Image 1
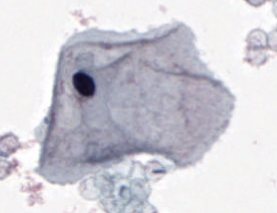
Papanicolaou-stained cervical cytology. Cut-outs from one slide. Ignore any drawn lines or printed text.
The finding here is superficial squamous cell(s).
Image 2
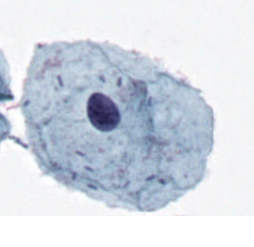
Interpretation: intermediate squamous cell(s).
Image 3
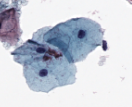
The finding here is intermediate squamous cell(s).
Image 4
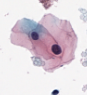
Seen here: superficial squamous cell(s) (category: normal cellular component).
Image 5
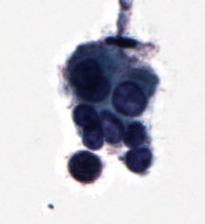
Read as atypical endocervical cells, NOS.
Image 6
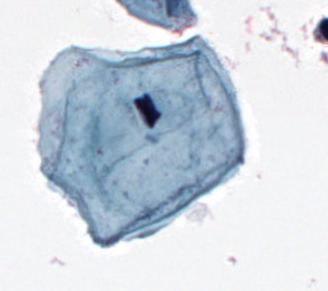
Interpretation: intermediate squamous cell(s).